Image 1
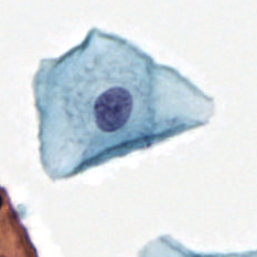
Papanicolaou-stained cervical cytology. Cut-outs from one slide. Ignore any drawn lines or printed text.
The finding here is atypical squamous cells of undetermined significance (ASC-US).
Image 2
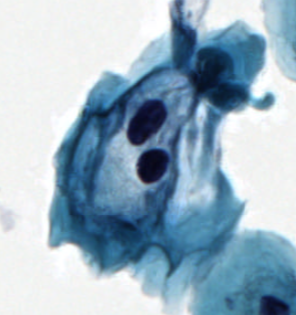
LSIL. Category: epithelial cell abnormality, squamous.
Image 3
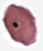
Superficial squamous cell(s).